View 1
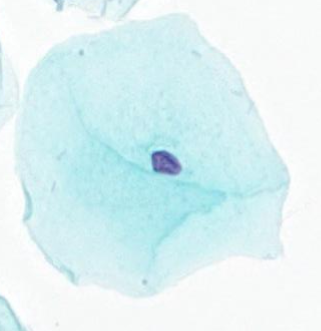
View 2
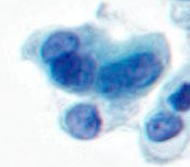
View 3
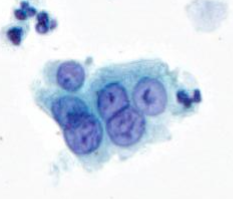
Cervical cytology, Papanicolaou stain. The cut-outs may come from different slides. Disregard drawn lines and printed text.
{"view_1": "intermediate squamous cell(s)", "view_2": "HSIL", "view_3": "atypical endocervical cells, NOS"}